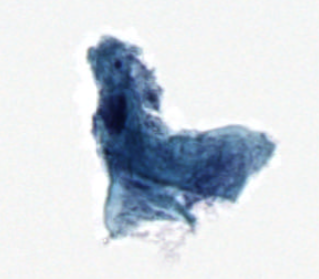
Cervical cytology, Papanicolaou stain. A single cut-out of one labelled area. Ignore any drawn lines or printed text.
Seen here: endocervical cell(s) (category: normal cellular component).